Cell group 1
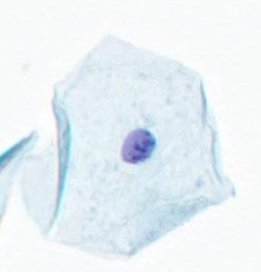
Gynecologic cytology (Pap test).
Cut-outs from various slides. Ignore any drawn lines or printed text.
Finding: atypical squamous cells of undetermined significance (ASC-US)
Category: epithelial cell abnormality, squamous
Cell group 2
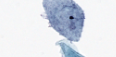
Finding: Gardnerella vaginalis (shift in flora suggestive of bacterial vaginosis)
Category: organism
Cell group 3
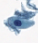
Finding: intermediate squamous cell(s)
Category: normal cellular component